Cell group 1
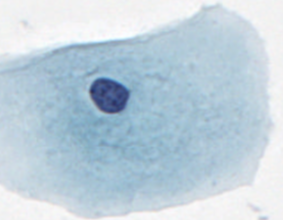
Pap test, light microscopy.
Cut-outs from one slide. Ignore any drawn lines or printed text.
Read as intermediate squamous cell(s).
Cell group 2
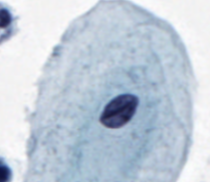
Intermediate squamous cell(s). Category: normal cellular component.